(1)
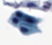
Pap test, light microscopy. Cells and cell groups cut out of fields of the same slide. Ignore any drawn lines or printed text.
Interpretation: squamous metaplasia.
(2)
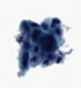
This shows squamous metaplasia.
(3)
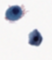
Interpretation: squamous metaplasia.
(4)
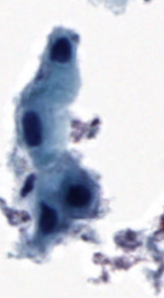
Squamous metaplasia.
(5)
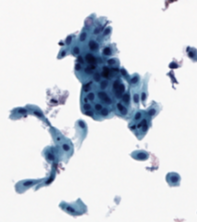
Interpretation: squamous metaplasia.
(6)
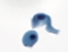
Seen here: squamous metaplasia (category: non-neoplastic finding).
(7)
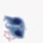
Read as squamous metaplasia.
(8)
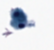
Read as squamous metaplasia.